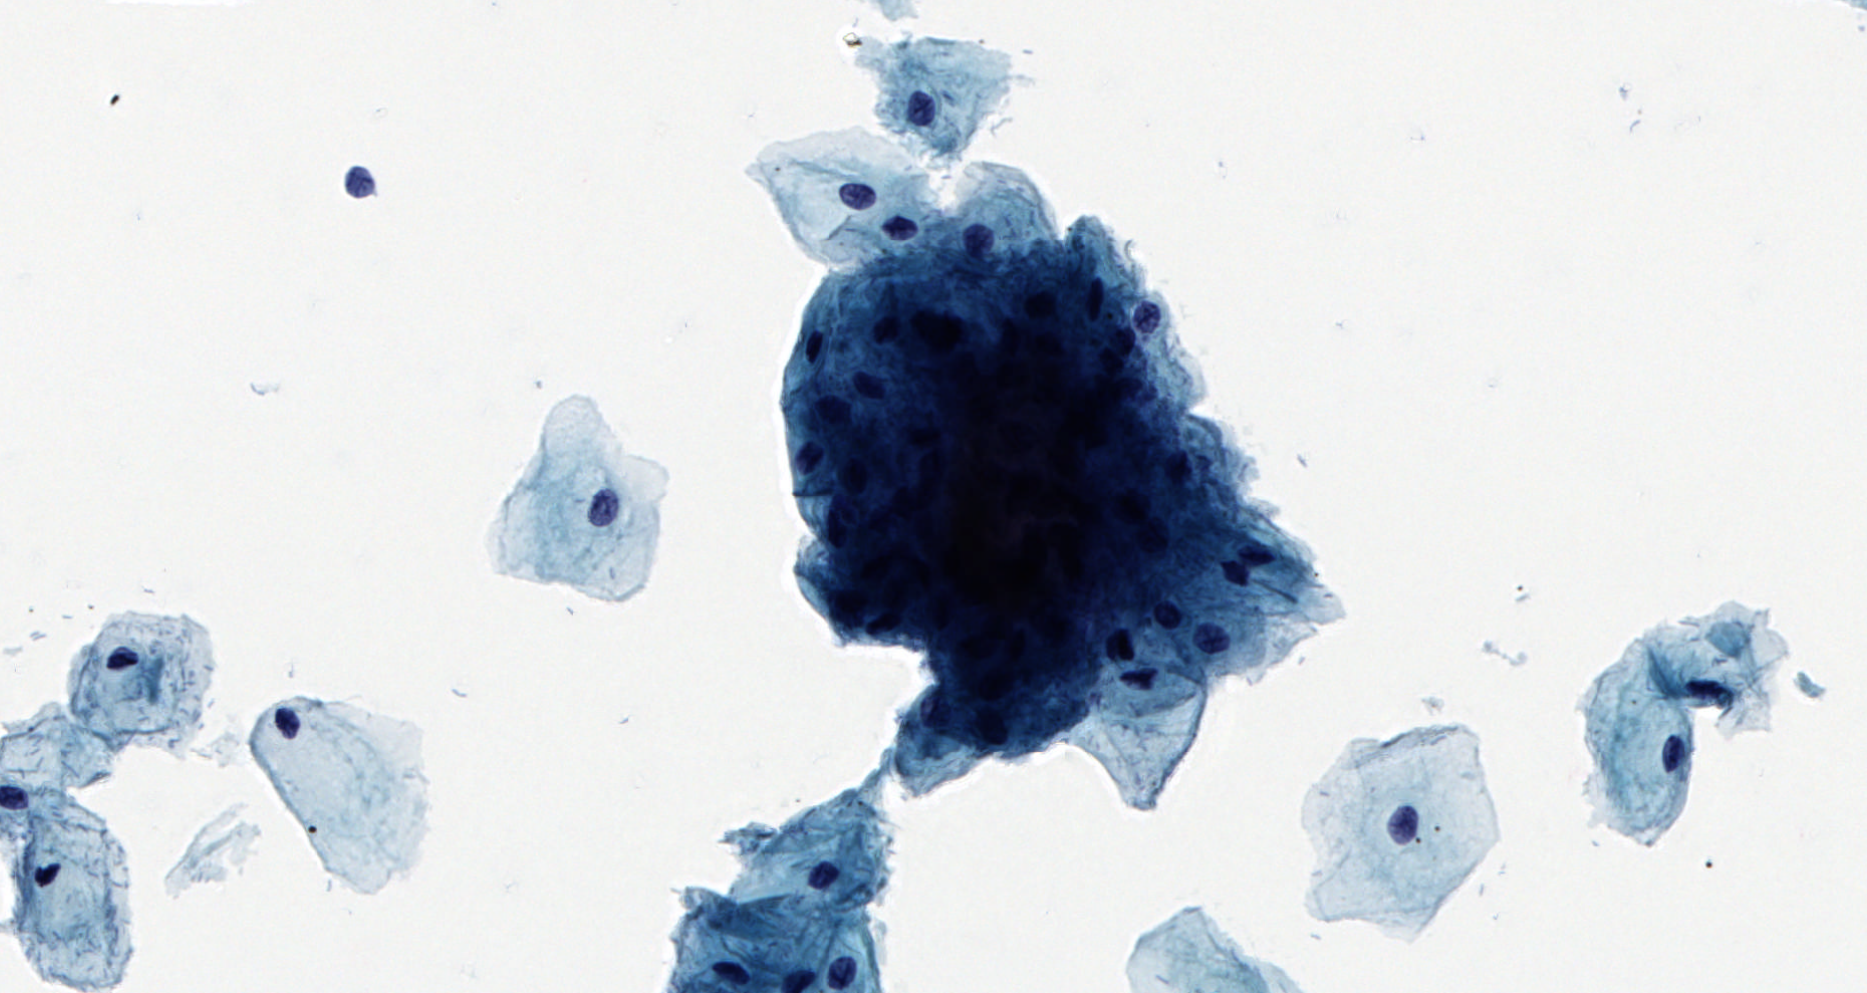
Cervical Pap test under the microscope.
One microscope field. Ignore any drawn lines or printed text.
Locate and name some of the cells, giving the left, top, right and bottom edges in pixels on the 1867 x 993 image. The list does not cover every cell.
Intermediate squamous cell(s) at left=451, top=315, right=742, bottom=665
Intermediate squamous cell(s) at left=1279, top=692, right=1529, bottom=940